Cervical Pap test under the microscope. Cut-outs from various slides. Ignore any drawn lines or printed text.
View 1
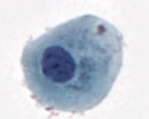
Read as intermediate squamous cell(s).
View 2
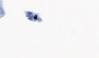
The finding here is neutrophil(s).
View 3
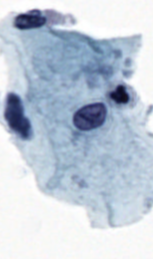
Intermediate squamous cell(s).
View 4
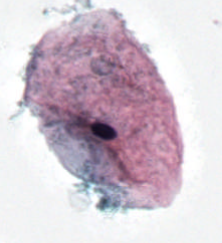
Seen here: superficial squamous cell(s) (category: normal cellular component).
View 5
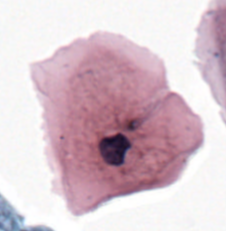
Superficial squamous cell(s). Category: normal cellular component.